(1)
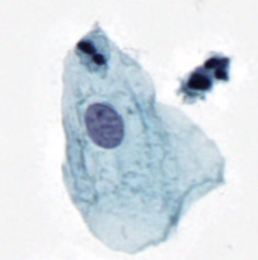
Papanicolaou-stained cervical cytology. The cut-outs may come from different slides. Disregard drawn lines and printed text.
Finding: intermediate squamous cell(s)
Category: normal cellular component
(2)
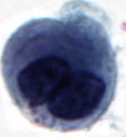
Finding: low-grade squamous intraepithelial lesion (LSIL)
Category: epithelial cell abnormality, squamous
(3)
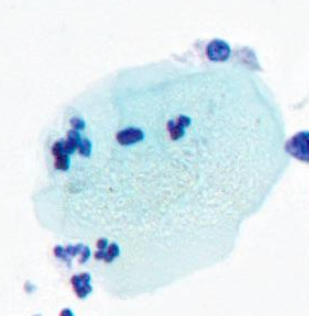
Finding: superficial squamous cell(s)
Category: normal cellular component
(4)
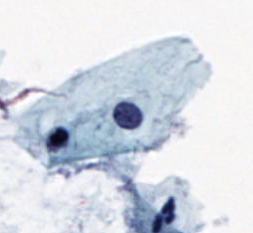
Finding: intermediate squamous cell(s)
Category: normal cellular component
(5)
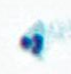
Finding: polymorphonuclear neutrophil(s)
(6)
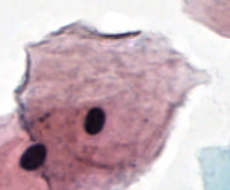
Finding: superficial squamous cell(s)
Category: normal cellular component